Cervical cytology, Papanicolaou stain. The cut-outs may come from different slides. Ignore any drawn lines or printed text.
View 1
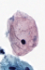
This shows superficial squamous cell(s).
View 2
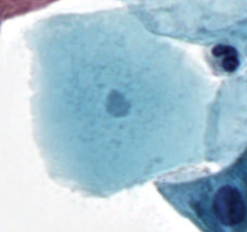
Seen here: superficial squamous cell(s) (category: normal cellular component).
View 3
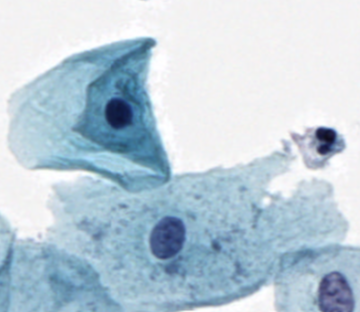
Intermediate squamous cell(s).